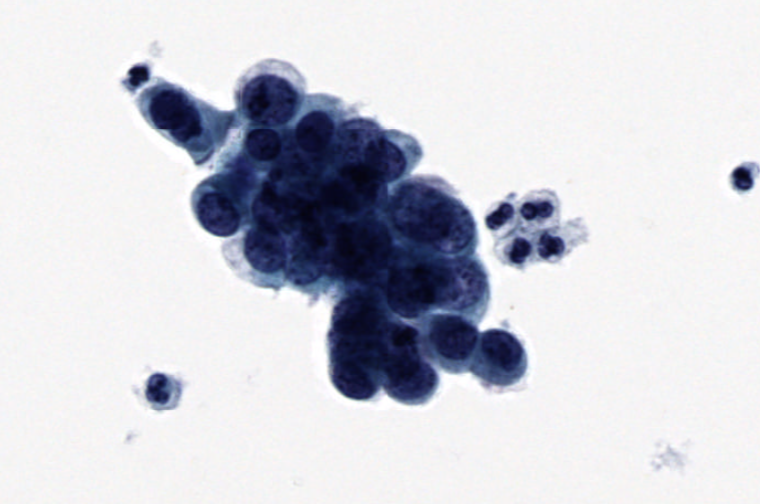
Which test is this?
Pap test, light microscopy.
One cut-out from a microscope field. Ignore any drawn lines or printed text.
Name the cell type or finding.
Interpretation: ASC-H.